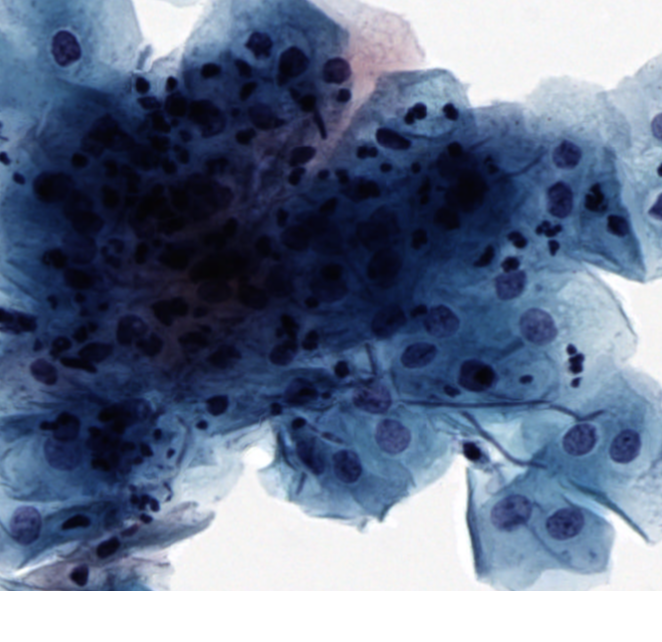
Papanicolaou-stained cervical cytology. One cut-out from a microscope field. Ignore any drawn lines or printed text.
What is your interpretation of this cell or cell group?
Candida spp. Category: organism.